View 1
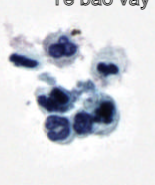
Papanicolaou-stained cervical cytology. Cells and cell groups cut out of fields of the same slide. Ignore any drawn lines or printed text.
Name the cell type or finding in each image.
Interpretation: polymorphonuclear neutrophil(s).
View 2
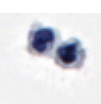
This shows polymorphonuclear neutrophil(s).
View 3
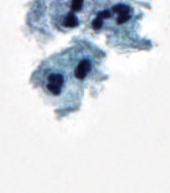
This shows polymorphonuclear neutrophil(s).
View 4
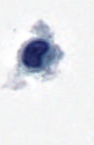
The finding here is polymorphonuclear neutrophil(s).
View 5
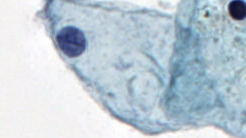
Interpretation: intermediate squamous cell(s).